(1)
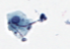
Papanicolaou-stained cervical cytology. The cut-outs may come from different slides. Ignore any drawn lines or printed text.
Fungal organisms morphologically consistent with Candida spp.
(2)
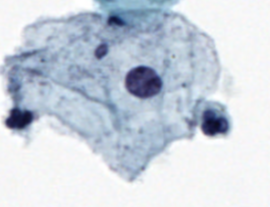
Intermediate squamous cell(s). Category: normal cellular component.
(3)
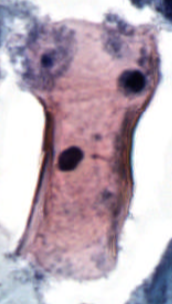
Interpretation: superficial squamous cell(s).
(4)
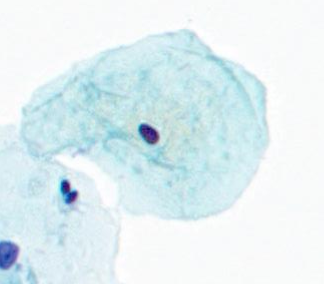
Superficial squamous cell(s).
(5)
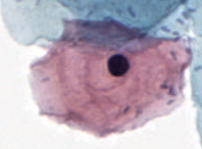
Seen here: superficial squamous cell(s) (category: normal cellular component).